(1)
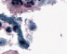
Papanicolaou-stained cervical cytology.
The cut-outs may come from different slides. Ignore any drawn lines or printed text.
{"finding": "Trichomonas vaginalis", "category": "organism"}
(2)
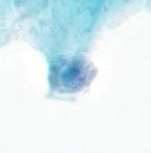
{"finding": "Trichomonas vaginalis", "category": "organism"}
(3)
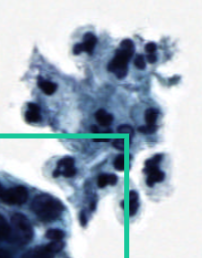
{"finding": "neutrophil(s)"}
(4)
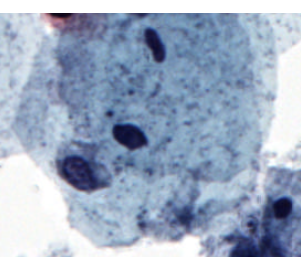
{"finding": "intermediate squamous cell(s)", "category": "normal cellular component"}